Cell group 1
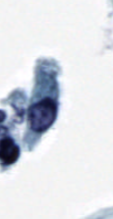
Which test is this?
Cervical Pap test under the microscope.
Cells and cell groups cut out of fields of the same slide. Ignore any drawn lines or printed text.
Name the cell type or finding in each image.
This shows endocervical glandular cell(s).
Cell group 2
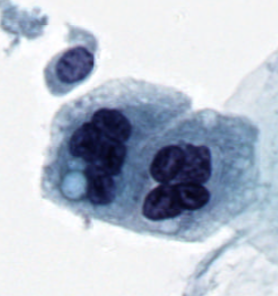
This shows ASC-H.
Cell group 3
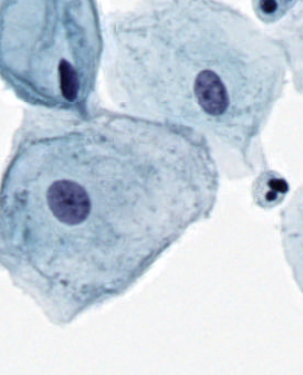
Seen here: intermediate squamous cell(s) (category: normal cellular component).
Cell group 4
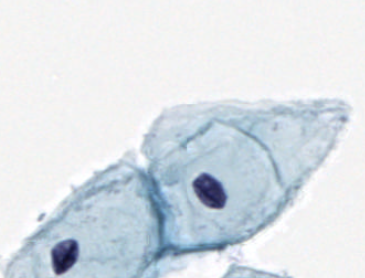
Seen here: intermediate squamous cell(s) (category: normal cellular component).
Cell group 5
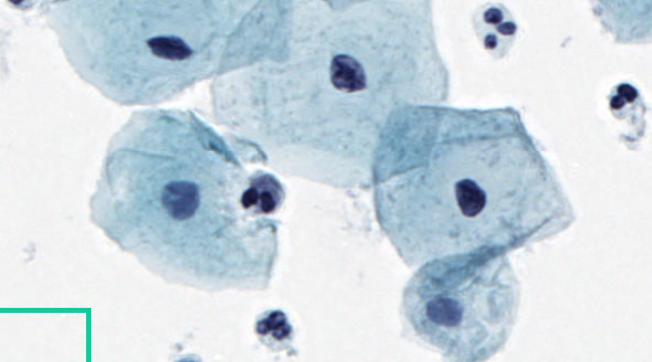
This shows intermediate squamous cell(s).